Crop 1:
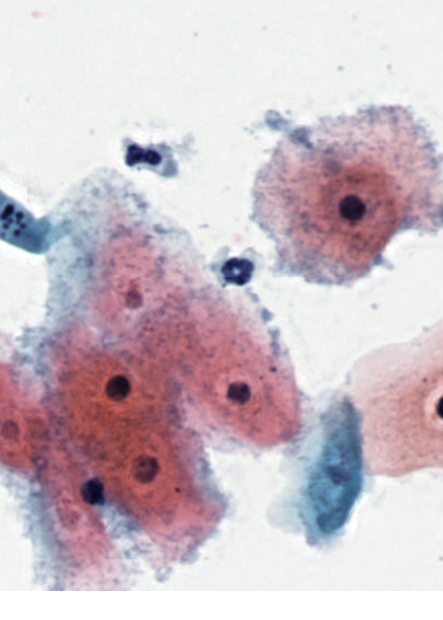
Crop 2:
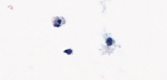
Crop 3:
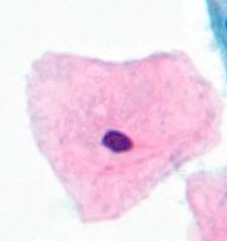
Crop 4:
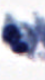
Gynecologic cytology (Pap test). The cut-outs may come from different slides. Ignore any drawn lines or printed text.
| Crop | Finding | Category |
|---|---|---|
| 1 | Gardnerella vaginalis (shift in flora suggestive of bacterial vaginosis) | organism |
| 2 | polymorphonuclear neutrophil(s) | - |
| 3 | superficial squamous cell(s) | normal cellular component |
| 4 | polymorphonuclear neutrophil(s) | - |